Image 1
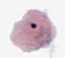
Gynecologic cytology (Pap test).
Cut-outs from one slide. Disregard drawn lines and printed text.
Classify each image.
Read as Gardnerella vaginalis.
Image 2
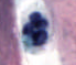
Read as polymorphonuclear neutrophil(s).
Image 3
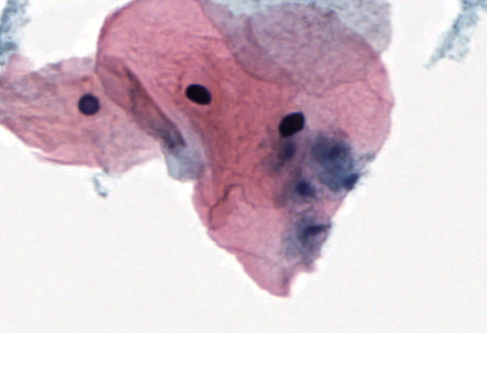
Seen here: superficial squamous cell(s) (category: normal cellular component).
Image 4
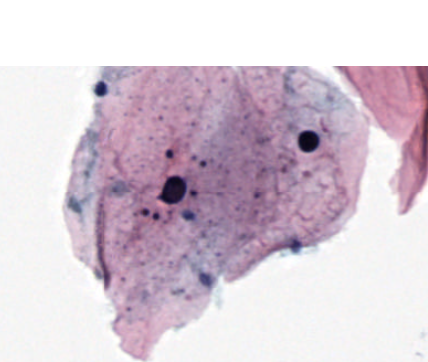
Seen here: Gardnerella vaginalis (category: organism).
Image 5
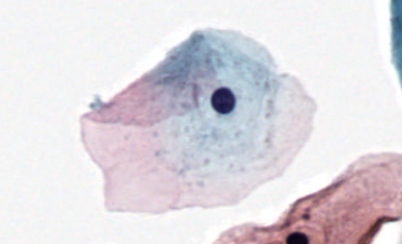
Gardnerella vaginalis. Category: organism.
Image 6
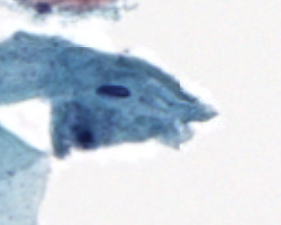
Read as Gardnerella vaginalis.
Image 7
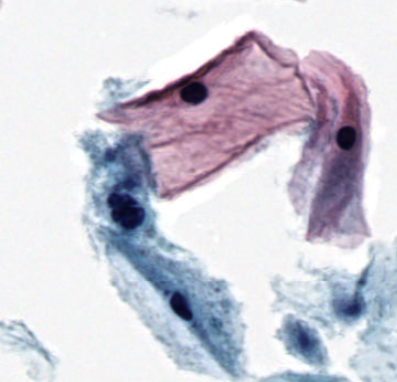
Gardnerella vaginalis. Category: organism.
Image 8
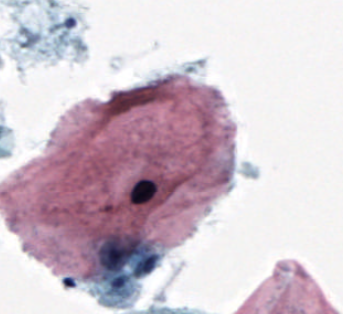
This shows Gardnerella vaginalis.